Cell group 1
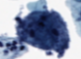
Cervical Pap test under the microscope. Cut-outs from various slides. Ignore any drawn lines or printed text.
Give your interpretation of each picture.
Interpretation: Gardnerella vaginalis.
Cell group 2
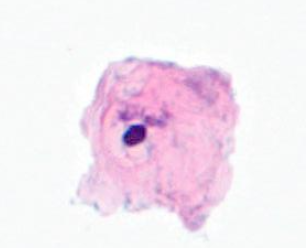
The finding here is superficial squamous cell(s).
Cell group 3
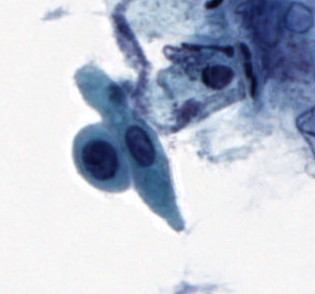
Seen here: ASC-US (category: epithelial cell abnormality, squamous).
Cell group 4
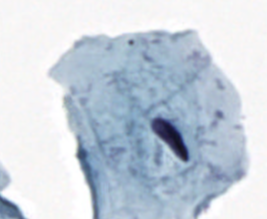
Read as superficial squamous cell(s).